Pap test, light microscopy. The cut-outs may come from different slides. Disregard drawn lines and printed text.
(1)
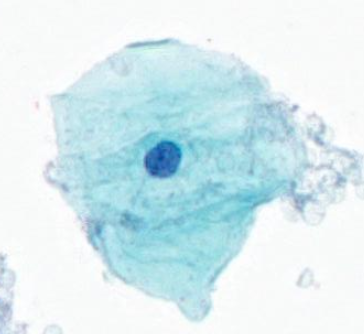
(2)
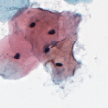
Image 1: intermediate squamous cell(s)
Image 2: superficial squamous cell(s)